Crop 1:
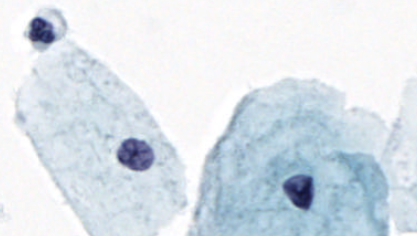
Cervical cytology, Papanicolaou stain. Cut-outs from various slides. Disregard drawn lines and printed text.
Seen here: intermediate squamous cell(s) (category: normal cellular component).
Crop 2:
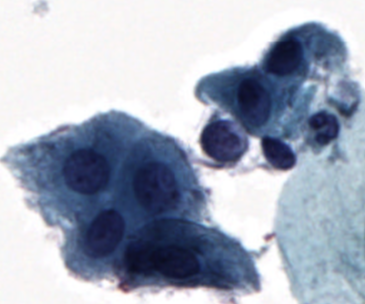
This shows squamous metaplasia.
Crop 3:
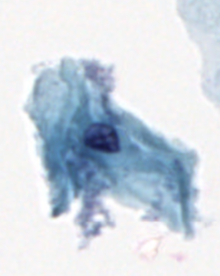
Superficial squamous cell(s). Category: normal cellular component.
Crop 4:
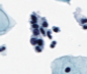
This shows polymorphonuclear neutrophil(s).
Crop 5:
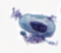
The finding here is high-grade squamous intraepithelial lesion (HSIL).
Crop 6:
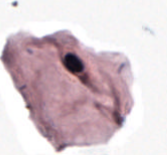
The finding here is superficial squamous cell(s).
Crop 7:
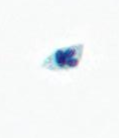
Read as polymorphonuclear neutrophil(s).
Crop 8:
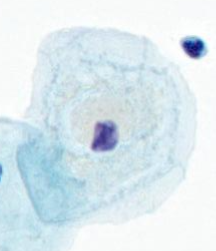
This shows intermediate squamous cell(s).